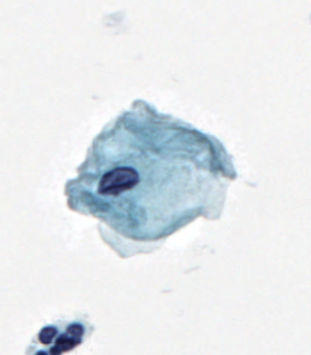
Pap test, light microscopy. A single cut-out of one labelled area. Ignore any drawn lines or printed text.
Finding: intermediate squamous cell(s)
Category: normal cellular component